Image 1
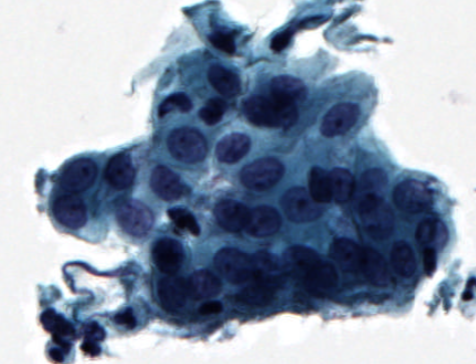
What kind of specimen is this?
Cervical Pap test under the microscope.
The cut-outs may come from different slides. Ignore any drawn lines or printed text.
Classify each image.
Endocervical cells with repair.
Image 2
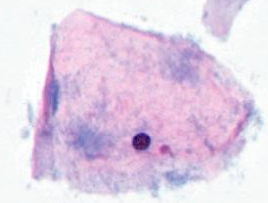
Interpretation: superficial squamous cell(s).
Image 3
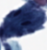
Interpretation: shift in flora suggestive of bacterial vaginosis.